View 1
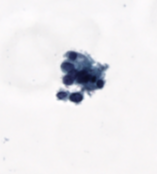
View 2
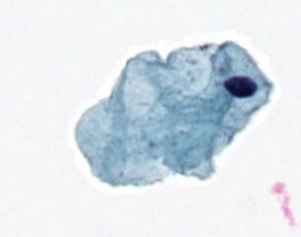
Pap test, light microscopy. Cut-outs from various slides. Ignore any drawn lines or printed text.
View 1: atypical endocervical cells, favor neoplastic
View 2: intermediate squamous cell(s)